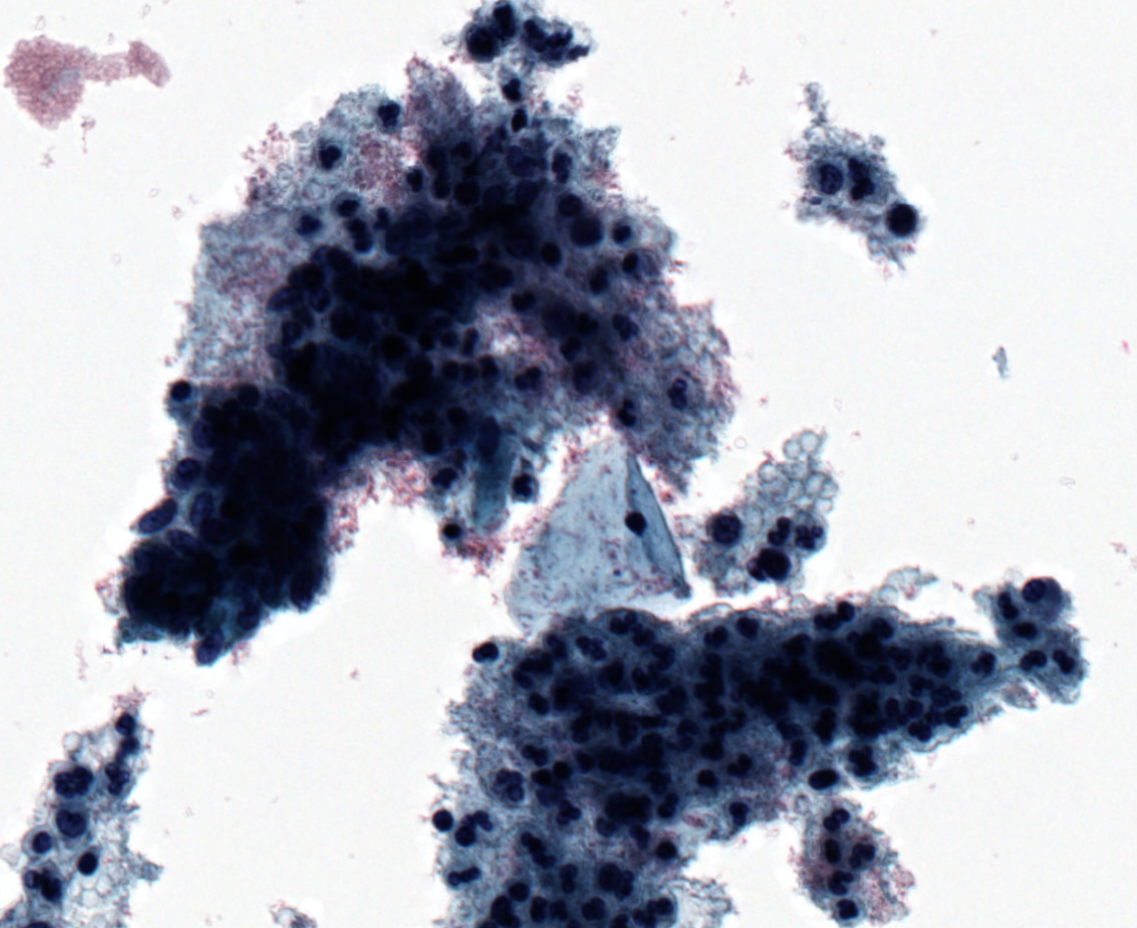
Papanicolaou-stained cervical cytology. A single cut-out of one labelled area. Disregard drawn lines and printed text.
Finding: polymorphonuclear neutrophil(s)